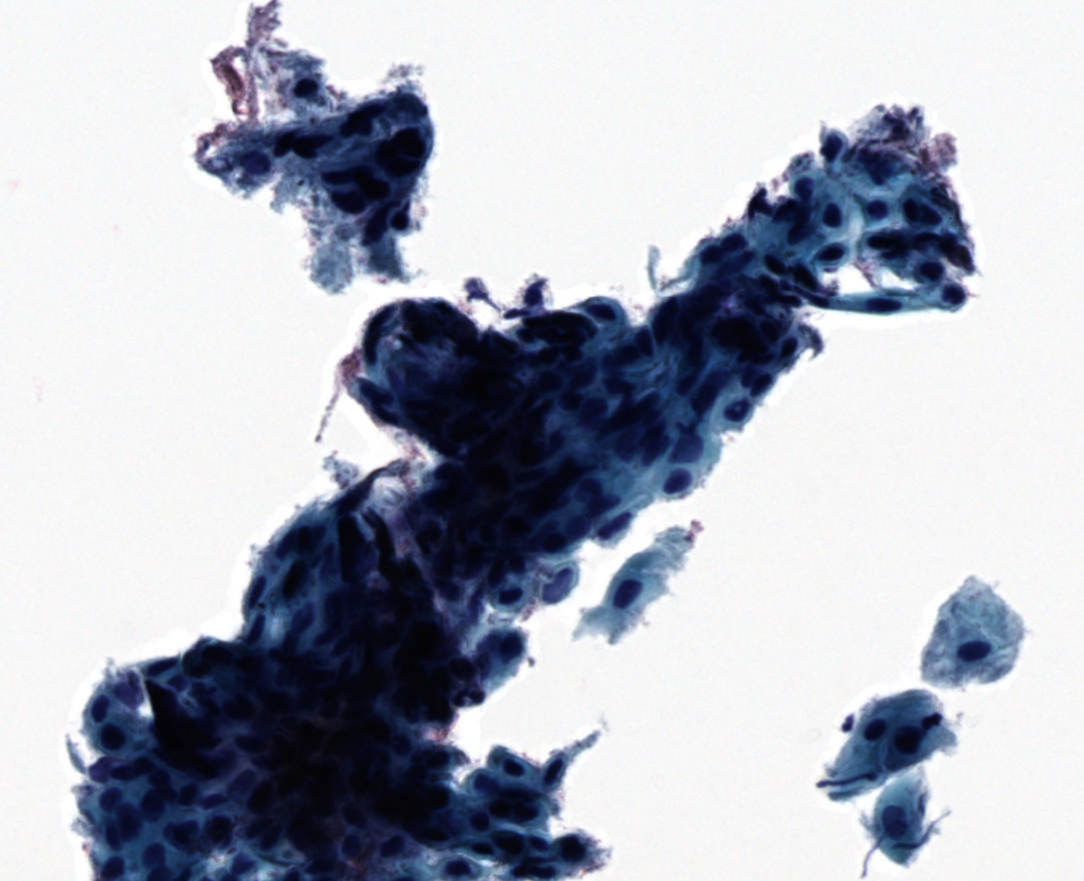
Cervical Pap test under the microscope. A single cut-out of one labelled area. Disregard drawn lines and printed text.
Finding: squamous metaplasia
Category: non-neoplastic finding